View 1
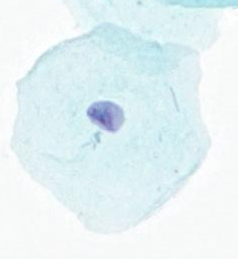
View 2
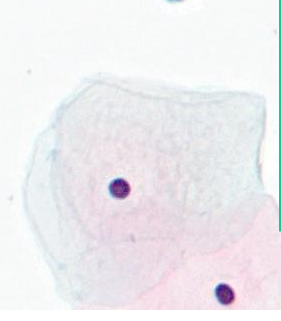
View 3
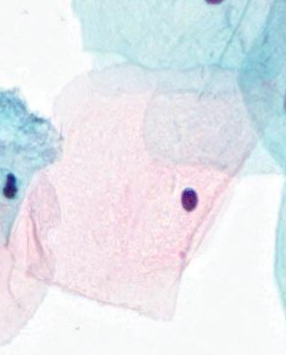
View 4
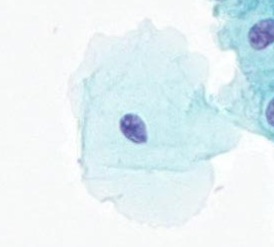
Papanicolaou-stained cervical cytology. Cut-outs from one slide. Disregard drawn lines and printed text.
View 1: intermediate squamous cell(s)
View 2: superficial squamous cell(s)
View 3: superficial squamous cell(s)
View 4: intermediate squamous cell(s)